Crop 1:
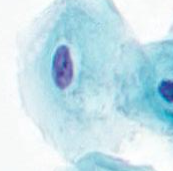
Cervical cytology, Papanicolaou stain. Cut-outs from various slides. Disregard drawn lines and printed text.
Finding: intermediate squamous cell(s)
Category: normal cellular component
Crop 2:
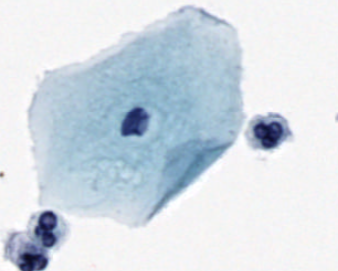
Finding: intermediate squamous cell(s)
Category: normal cellular component
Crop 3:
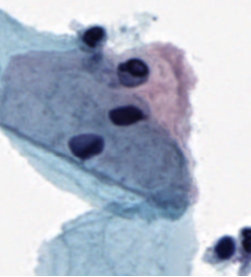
Finding: intermediate squamous cell(s)
Category: normal cellular component
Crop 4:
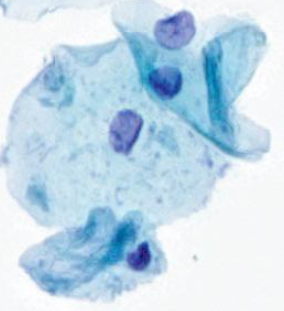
Finding: intermediate squamous cell(s)
Category: normal cellular component
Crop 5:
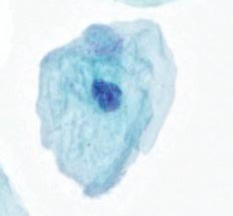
Finding: intermediate squamous cell(s)
Category: normal cellular component